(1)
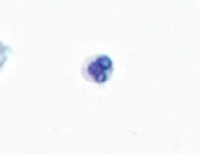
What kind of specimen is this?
Cervical Pap test under the microscope.
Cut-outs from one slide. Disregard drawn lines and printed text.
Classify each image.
Read as neutrophil(s).
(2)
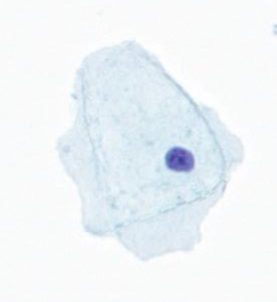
Superficial squamous cell(s).